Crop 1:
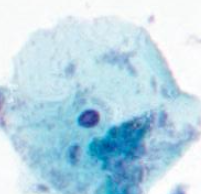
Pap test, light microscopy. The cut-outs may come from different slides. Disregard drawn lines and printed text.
The finding here is superficial squamous cell(s).
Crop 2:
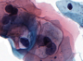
Interpretation: LSIL.
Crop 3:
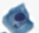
Interpretation: squamous metaplasia.
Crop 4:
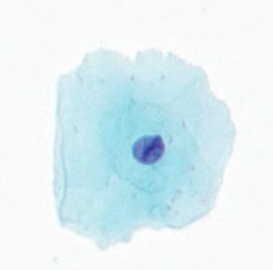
The finding here is intermediate squamous cell(s).
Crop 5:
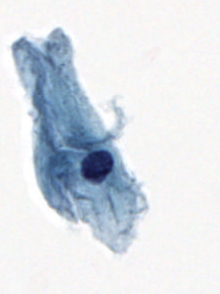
The finding here is intermediate squamous cell(s).